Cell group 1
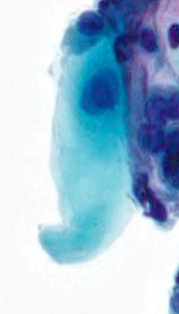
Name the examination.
Pap test, light microscopy.
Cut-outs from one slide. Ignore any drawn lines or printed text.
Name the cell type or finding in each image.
Interpretation: squamous metaplasia.
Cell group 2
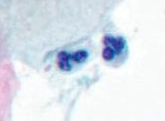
Read as polymorphonuclear neutrophil(s).